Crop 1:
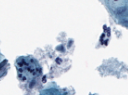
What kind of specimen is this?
Pap test, light microscopy.
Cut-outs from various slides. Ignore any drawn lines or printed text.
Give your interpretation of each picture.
Trichomonas vaginalis. Category: organism.
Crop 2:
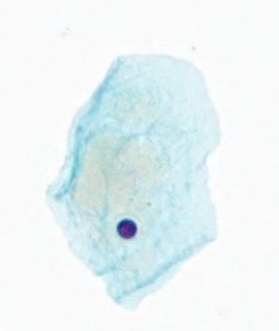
Read as superficial squamous cell(s).
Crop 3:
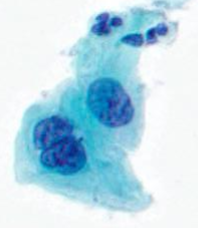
The finding here is LSIL.
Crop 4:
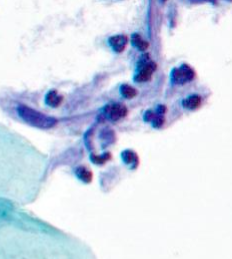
Read as polymorphonuclear neutrophil(s).
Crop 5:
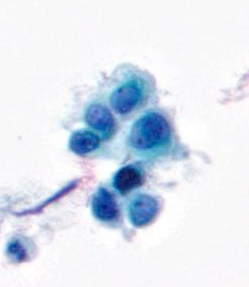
The finding here is high-grade squamous intraepithelial lesion (HSIL).
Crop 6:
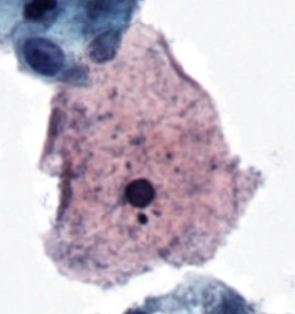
Superficial squamous cell(s). Category: normal cellular component.
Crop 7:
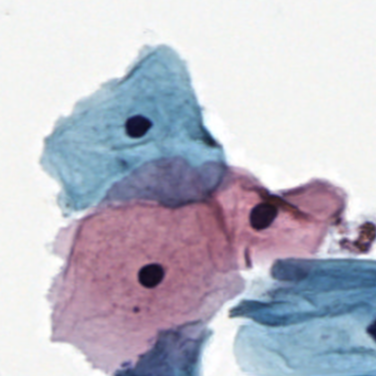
The finding here is superficial squamous cell(s).
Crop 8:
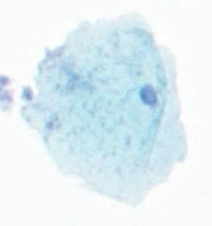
Read as intermediate squamous cell(s).